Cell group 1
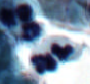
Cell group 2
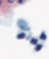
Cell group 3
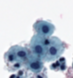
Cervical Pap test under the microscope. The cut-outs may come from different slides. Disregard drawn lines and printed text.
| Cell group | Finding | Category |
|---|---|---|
| 1 | polymorphonuclear neutrophil(s) | - |
| 2 | Trichomonas vaginalis | organism |
| 3 | parabasal cell(s) | normal cellular component |